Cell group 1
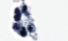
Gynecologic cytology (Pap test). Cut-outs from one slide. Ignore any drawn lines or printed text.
Interpretation: polymorphonuclear neutrophil(s).
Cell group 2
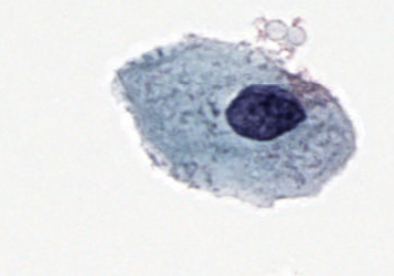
Interpretation: ASC-US.
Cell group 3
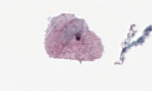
Read as superficial squamous cell(s).
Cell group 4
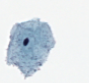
The finding here is superficial squamous cell(s).